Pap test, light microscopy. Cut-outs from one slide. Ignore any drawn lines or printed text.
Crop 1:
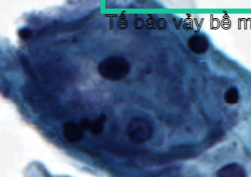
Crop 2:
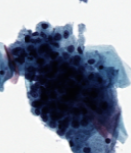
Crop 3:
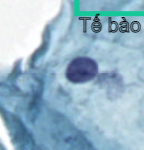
Crop 1: intermediate squamous cell(s)
Crop 2: endocervical cell(s)
Crop 3: intermediate squamous cell(s)